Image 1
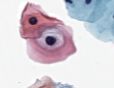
Papanicolaou-stained cervical cytology.
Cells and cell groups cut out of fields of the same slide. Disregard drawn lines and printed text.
ASC-US. Category: epithelial cell abnormality, squamous.
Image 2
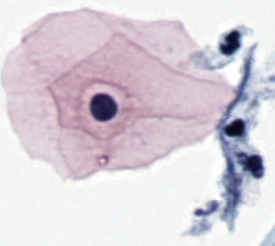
Seen here: superficial squamous cell(s) (category: normal cellular component).
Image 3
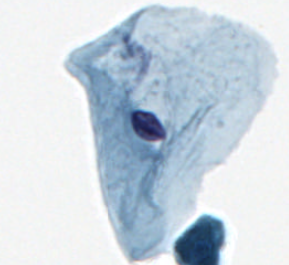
Intermediate squamous cell(s).
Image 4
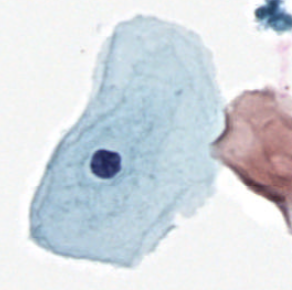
Read as superficial squamous cell(s).